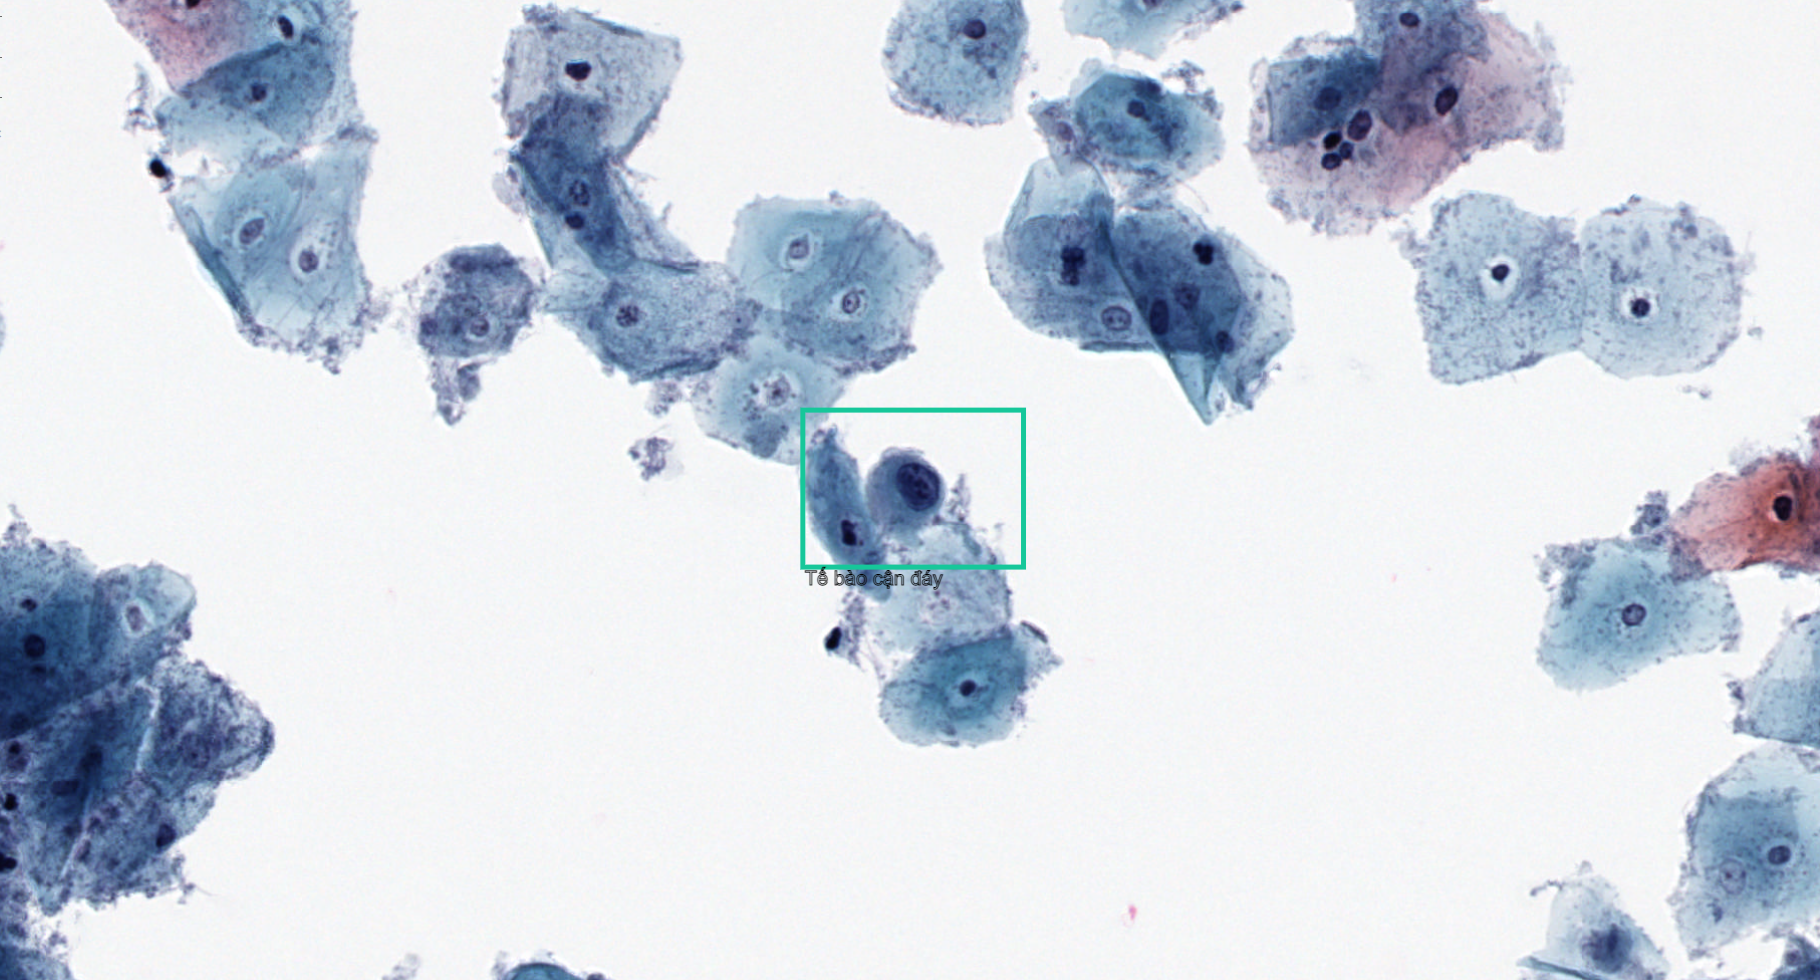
Cervical cytology, Papanicolaou stain.
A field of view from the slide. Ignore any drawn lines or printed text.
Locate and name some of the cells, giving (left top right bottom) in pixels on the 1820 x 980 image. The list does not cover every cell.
1. Squamous cell(s) with a perinuclear halo: (93 83 513 443)
2. ASC-H: (803 410 1024 567)
3. Squamous cell(s) with a perinuclear halo: (1335 137 1676 440)